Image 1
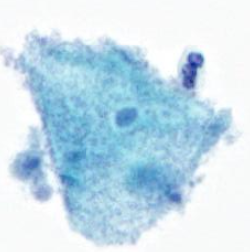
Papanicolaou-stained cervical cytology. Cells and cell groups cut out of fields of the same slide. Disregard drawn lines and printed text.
Trichomonas vaginalis. Category: organism.
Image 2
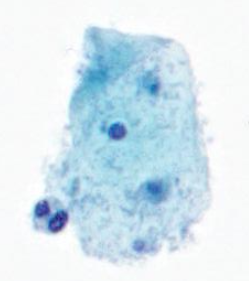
The finding here is shift in flora suggestive of bacterial vaginosis.
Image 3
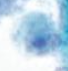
The finding here is Trichomonas vaginalis.
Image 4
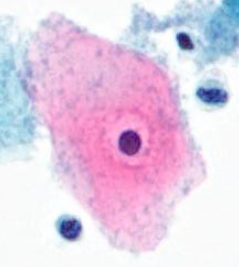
Interpretation: shift in flora suggestive of bacterial vaginosis.
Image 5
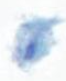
Interpretation: Trichomonas vaginalis.
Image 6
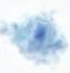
Read as Trichomonas vaginalis.
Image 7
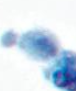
Trichomonas vaginalis.
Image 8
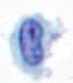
Read as histiocyte(s).